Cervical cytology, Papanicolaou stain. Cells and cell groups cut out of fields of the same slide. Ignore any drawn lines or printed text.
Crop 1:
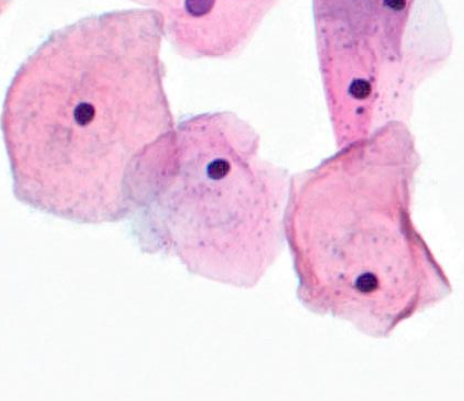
{"finding": "superficial squamous cell(s)", "category": "normal cellular component"}
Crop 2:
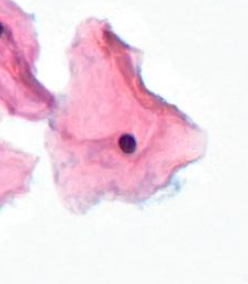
{"finding": "superficial squamous cell(s)", "category": "normal cellular component"}
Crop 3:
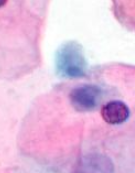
{"finding": "Trichomonas vaginalis", "category": "organism"}